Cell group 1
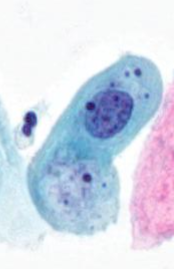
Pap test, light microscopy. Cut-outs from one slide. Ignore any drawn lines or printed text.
Finding: ASC-H
Category: epithelial cell abnormality, squamous
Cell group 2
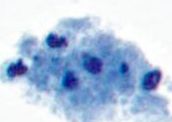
Finding: polymorphonuclear neutrophil(s)
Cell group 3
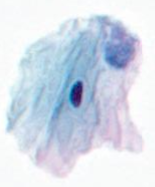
Finding: superficial squamous cell(s)
Category: normal cellular component
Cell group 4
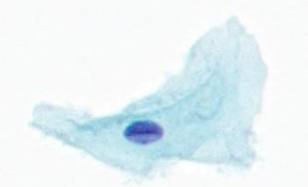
Finding: intermediate squamous cell(s)
Category: normal cellular component
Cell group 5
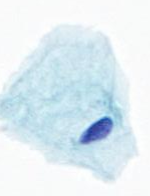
Finding: intermediate squamous cell(s)
Category: normal cellular component
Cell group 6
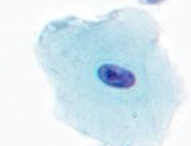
Finding: intermediate squamous cell(s)
Category: normal cellular component
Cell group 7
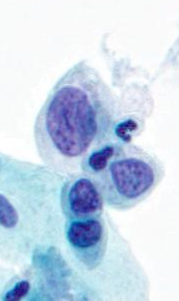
Finding: ASC-H
Category: epithelial cell abnormality, squamous
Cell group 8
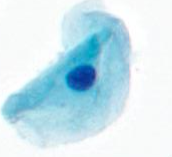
Finding: intermediate squamous cell(s)
Category: normal cellular component